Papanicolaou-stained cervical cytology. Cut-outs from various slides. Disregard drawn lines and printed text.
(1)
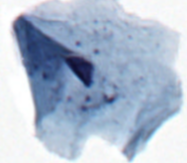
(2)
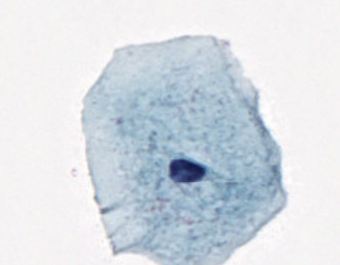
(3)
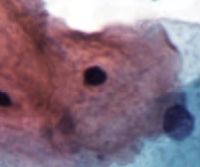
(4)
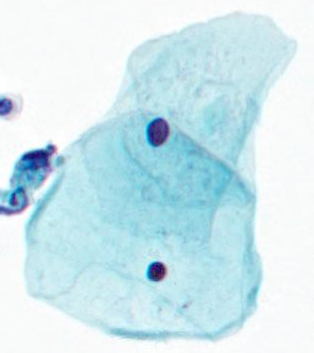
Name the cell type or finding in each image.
Image 1: superficial squamous cell(s)
Image 2: intermediate squamous cell(s)
Image 3: superficial squamous cell(s)
Image 4: superficial squamous cell(s)